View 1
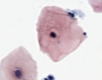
Cervical Pap test under the microscope.
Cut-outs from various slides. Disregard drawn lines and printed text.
Seen here: superficial squamous cell(s) (category: normal cellular component).
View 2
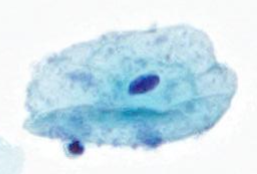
Interpretation: intermediate squamous cell(s).
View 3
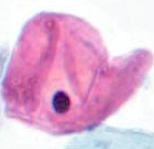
This shows superficial squamous cell(s).
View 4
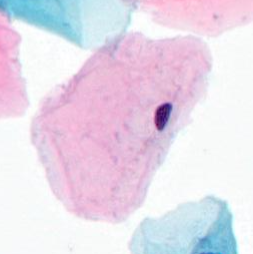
The finding here is superficial squamous cell(s).
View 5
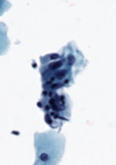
The finding here is endocervical glandular cell(s).
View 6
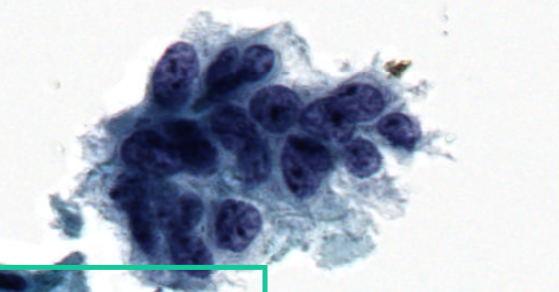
Atypical glandular cells, favor neoplastic.
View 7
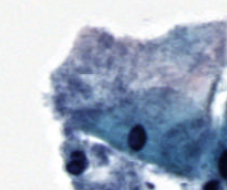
Read as Gardnerella vaginalis.
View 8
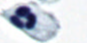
Polymorphonuclear neutrophil(s).